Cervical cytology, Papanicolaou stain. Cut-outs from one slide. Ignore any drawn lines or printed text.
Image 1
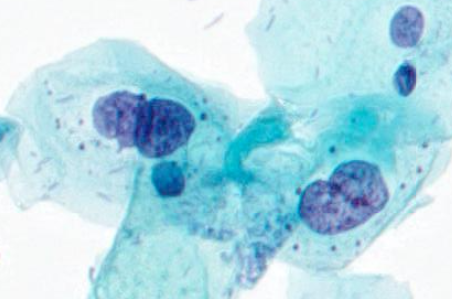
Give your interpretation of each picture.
Low-grade squamous intraepithelial lesion (LSIL).
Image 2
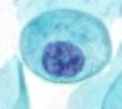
This shows ASC-H.
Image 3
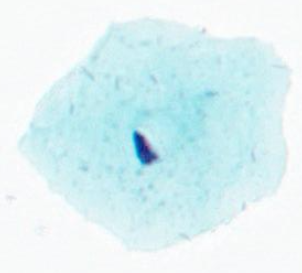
This shows superficial squamous cell(s).
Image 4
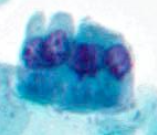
Seen here: endocervical cell(s) (category: normal cellular component).
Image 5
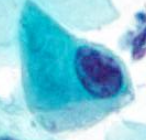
Read as ASC-H.
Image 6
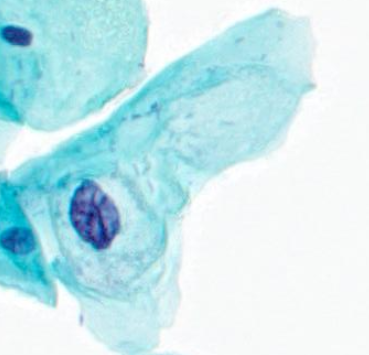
This shows low-grade squamous intraepithelial lesion (LSIL).